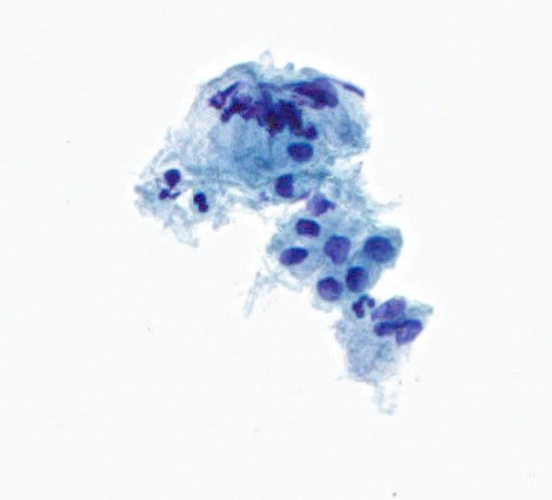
Gynecologic cytology (Pap test).
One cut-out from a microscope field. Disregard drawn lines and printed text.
Finding: endocervical glandular cell(s)
Category: normal cellular component